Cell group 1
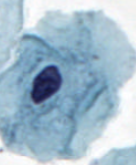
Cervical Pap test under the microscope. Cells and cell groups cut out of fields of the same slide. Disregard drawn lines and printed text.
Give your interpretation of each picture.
The finding here is intermediate squamous cell(s).
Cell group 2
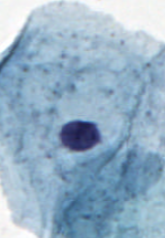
Seen here: intermediate squamous cell(s) (category: normal cellular component).
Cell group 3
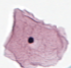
Seen here: superficial squamous cell(s) (category: normal cellular component).
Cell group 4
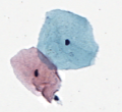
The finding here is superficial squamous cell(s).
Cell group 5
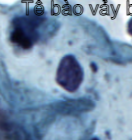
Read as intermediate squamous cell(s).
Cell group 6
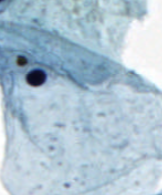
Superficial squamous cell(s). Category: normal cellular component.
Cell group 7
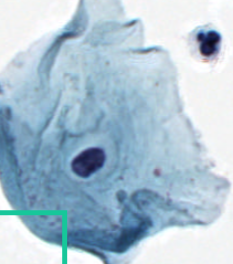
Seen here: intermediate squamous cell(s) (category: normal cellular component).
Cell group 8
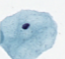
Superficial squamous cell(s). Category: normal cellular component.